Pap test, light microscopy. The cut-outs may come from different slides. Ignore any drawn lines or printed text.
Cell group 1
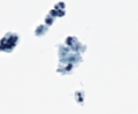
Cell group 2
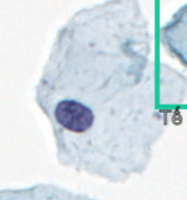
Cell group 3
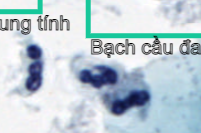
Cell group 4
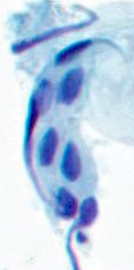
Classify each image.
Cell group 1: Trichomonas vaginalis
Cell group 2: intermediate squamous cell(s)
Cell group 3: neutrophil(s)
Cell group 4: squamous metaplasia